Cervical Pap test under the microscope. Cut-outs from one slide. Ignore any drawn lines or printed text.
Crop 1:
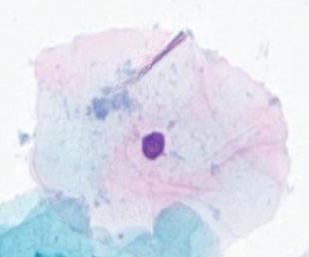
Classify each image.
This shows superficial squamous cell(s).
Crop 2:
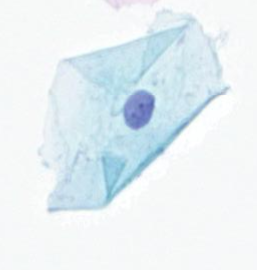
Intermediate squamous cell(s). Category: normal cellular component.